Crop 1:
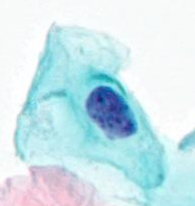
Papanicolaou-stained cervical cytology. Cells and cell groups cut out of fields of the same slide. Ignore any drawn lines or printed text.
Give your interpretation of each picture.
Interpretation: LSIL.
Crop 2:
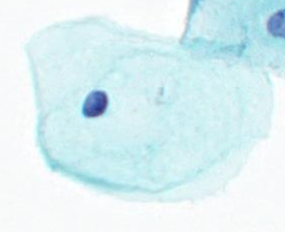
Superficial squamous cell(s). Category: normal cellular component.
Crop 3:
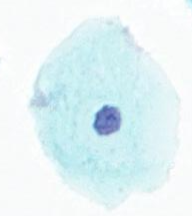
This shows intermediate squamous cell(s).
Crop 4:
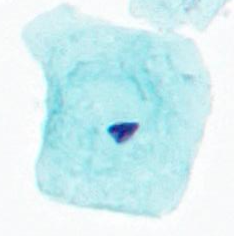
Superficial squamous cell(s). Category: normal cellular component.
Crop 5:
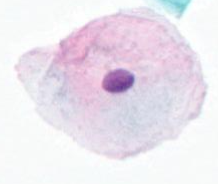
Seen here: intermediate squamous cell(s) (category: normal cellular component).
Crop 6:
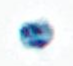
Read as neutrophil(s).
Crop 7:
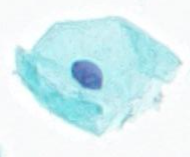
This shows intermediate squamous cell(s).
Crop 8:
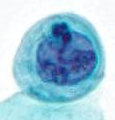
High-grade squamous intraepithelial lesion (HSIL).